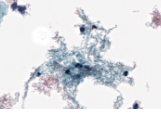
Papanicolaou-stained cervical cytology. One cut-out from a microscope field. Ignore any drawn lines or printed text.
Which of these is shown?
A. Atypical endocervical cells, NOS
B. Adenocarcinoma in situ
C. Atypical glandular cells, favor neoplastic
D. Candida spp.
D. Candida spp.